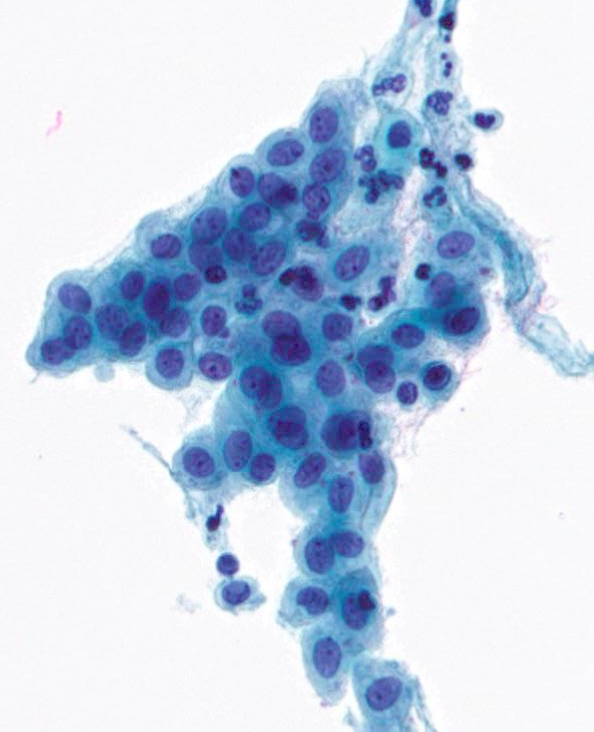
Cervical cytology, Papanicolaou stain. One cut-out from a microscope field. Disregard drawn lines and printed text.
Finding: parabasal cell(s)
Category: normal cellular component